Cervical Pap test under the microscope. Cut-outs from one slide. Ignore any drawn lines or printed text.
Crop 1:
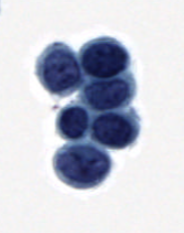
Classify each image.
Read as HSIL.
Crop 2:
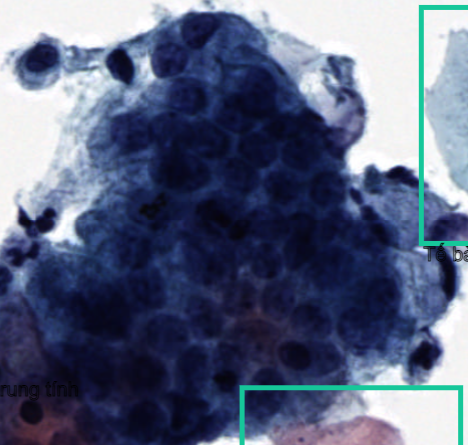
This shows endocervical glandular cell(s).
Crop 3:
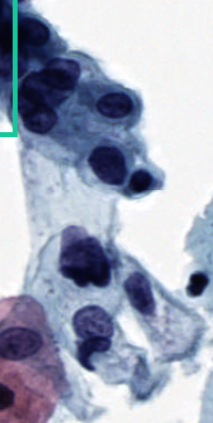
Interpretation: HSIL.
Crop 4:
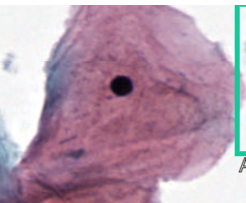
Superficial squamous cell(s). Category: normal cellular component.